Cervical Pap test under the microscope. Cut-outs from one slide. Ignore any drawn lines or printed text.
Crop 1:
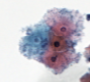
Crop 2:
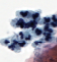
{"crop_1": "Gardnerella vaginalis", "crop_2": "neutrophil(s)"}